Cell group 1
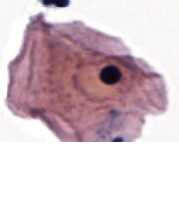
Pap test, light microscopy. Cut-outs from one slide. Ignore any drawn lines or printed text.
This shows superficial squamous cell(s).
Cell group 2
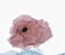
Read as superficial squamous cell(s).
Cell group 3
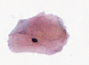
Superficial squamous cell(s).
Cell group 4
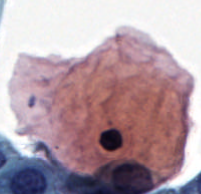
Seen here: superficial squamous cell(s) (category: normal cellular component).